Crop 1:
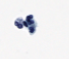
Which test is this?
Gynecologic cytology (Pap test).
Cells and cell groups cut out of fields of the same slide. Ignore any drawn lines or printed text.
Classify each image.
Polymorphonuclear neutrophil(s).
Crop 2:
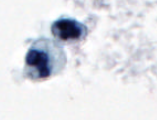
Interpretation: polymorphonuclear neutrophil(s).
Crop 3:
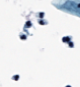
This shows polymorphonuclear neutrophil(s).